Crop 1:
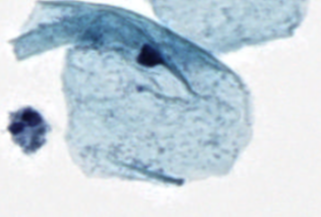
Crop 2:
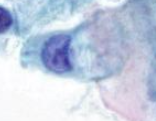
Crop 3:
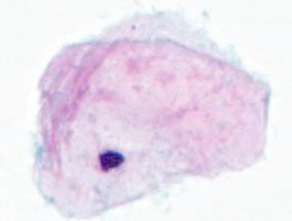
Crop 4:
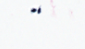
Cervical Pap test under the microscope.
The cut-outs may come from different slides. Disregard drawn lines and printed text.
{"crop_1": "superficial squamous cell(s)", "crop_2": "endocervical cell(s)", "crop_3": "superficial squamous cell(s)", "crop_4": "neutrophil(s)"}